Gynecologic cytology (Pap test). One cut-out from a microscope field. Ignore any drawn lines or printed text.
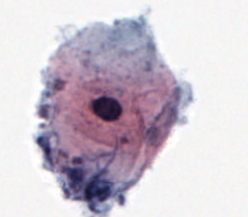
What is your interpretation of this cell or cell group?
Superficial squamous cell(s). Category: normal cellular component.